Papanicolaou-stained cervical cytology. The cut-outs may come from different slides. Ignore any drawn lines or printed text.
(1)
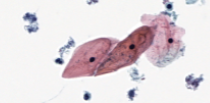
The finding here is superficial squamous cell(s).
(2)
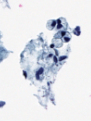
This shows endocervical glandular cell(s).